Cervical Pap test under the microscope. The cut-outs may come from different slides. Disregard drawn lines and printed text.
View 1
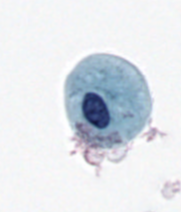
Read as parabasal cell(s).
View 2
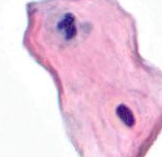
Read as superficial squamous cell(s).
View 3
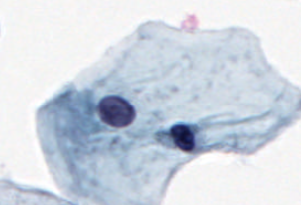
Intermediate squamous cell(s).
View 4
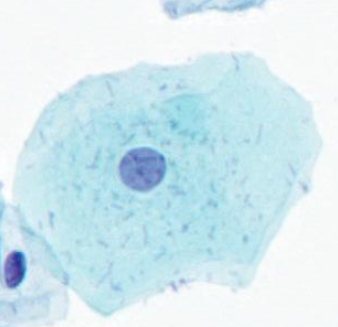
Interpretation: intermediate squamous cell(s).